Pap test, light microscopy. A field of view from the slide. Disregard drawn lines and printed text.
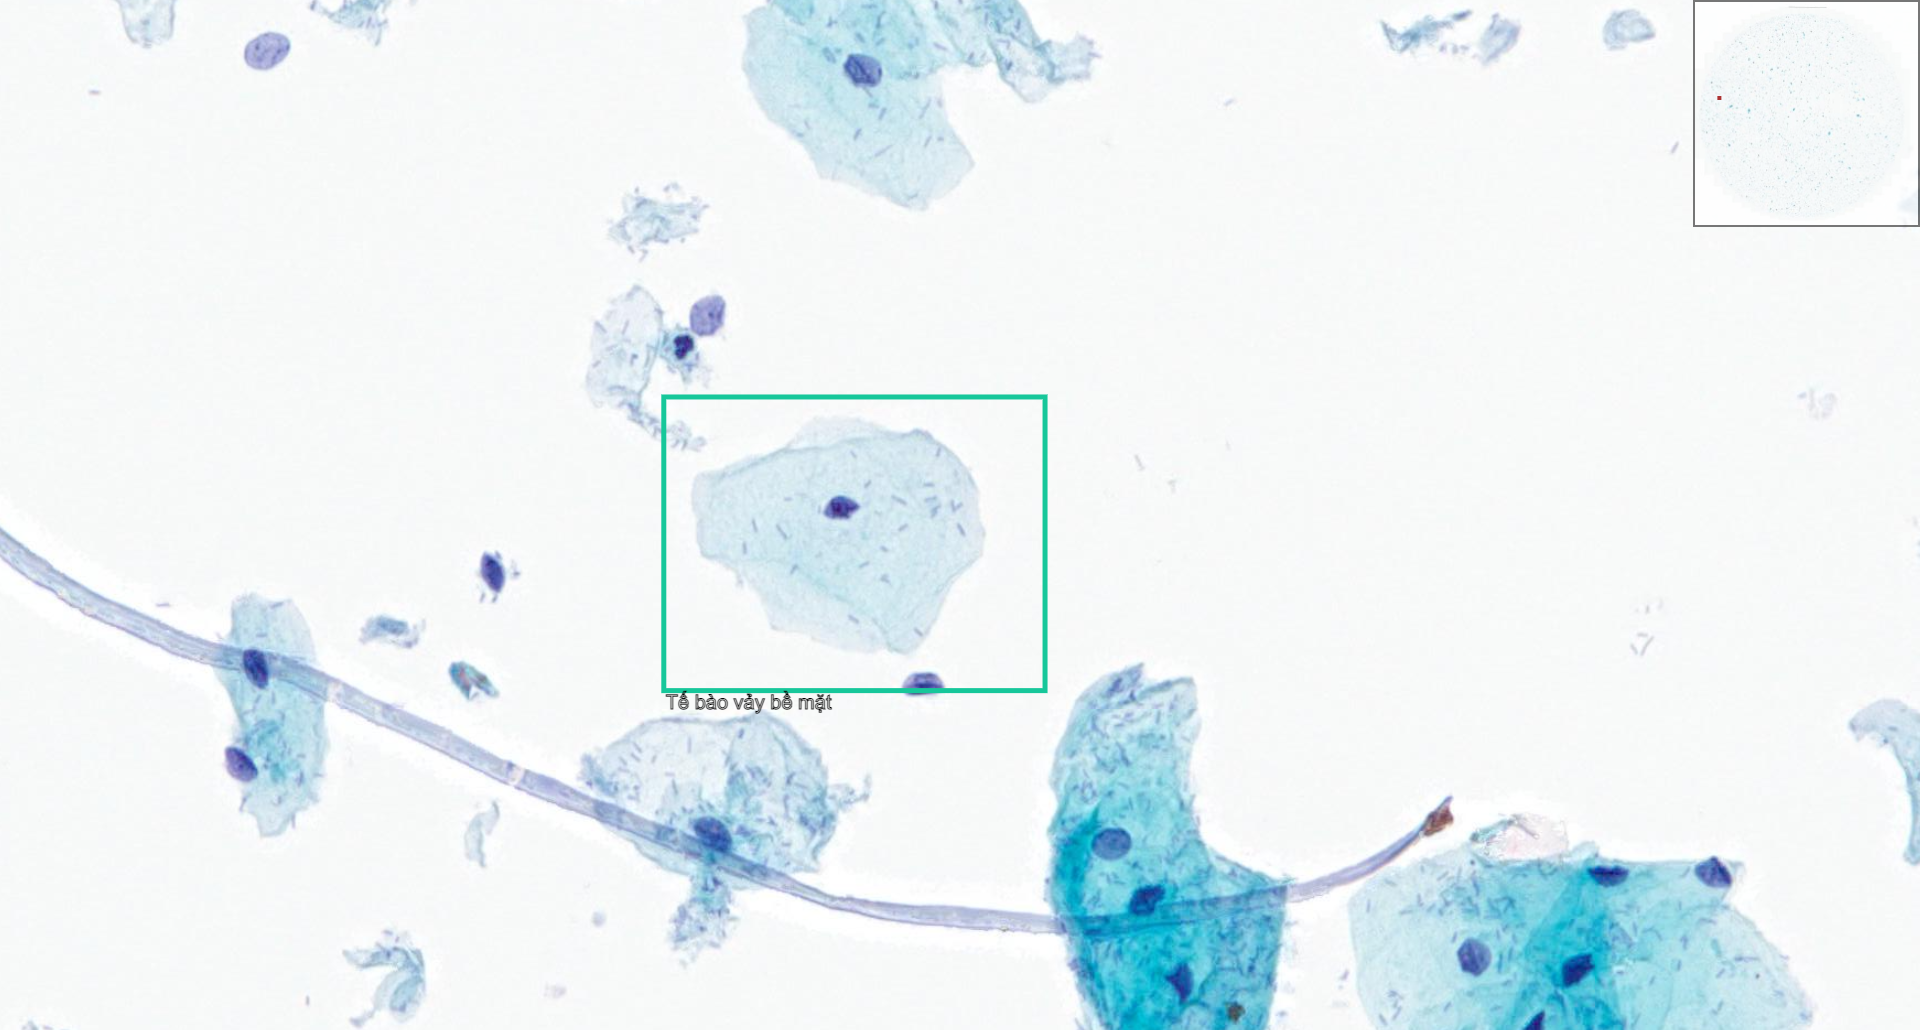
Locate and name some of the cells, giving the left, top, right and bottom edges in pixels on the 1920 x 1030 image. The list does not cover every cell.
Lymphocyte(s) at left=227, top=25, right=302, bottom=94
Superficial squamous cell(s) at left=664, top=397, right=1045, bottom=691